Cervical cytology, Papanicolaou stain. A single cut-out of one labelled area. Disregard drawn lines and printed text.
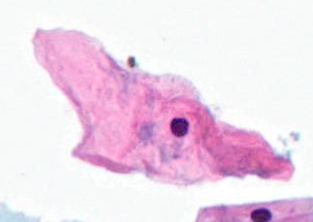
Read as superficial squamous cell(s).